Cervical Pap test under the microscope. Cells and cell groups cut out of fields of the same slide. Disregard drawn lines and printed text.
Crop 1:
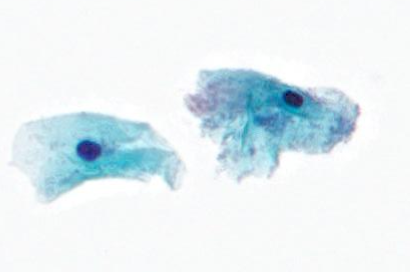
Finding: superficial squamous cell(s)
Category: normal cellular component
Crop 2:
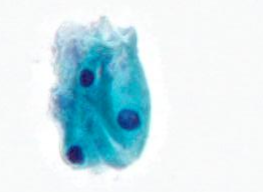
Finding: intermediate squamous cell(s)
Category: normal cellular component
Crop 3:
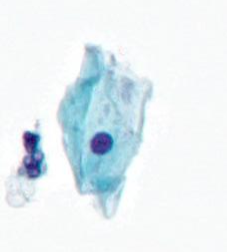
Finding: intermediate squamous cell(s)
Category: normal cellular component
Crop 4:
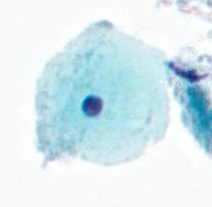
Finding: superficial squamous cell(s)
Category: normal cellular component